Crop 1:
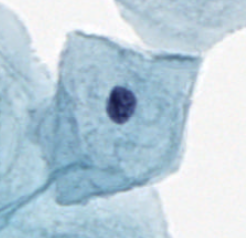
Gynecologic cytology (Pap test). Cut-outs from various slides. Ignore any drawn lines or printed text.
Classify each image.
This shows intermediate squamous cell(s).
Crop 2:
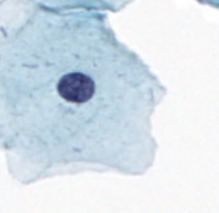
Intermediate squamous cell(s).
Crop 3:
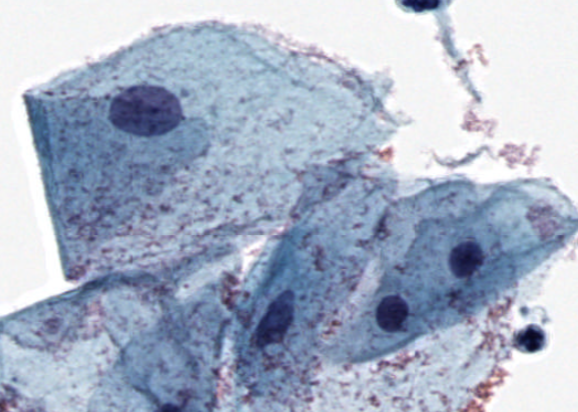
Interpretation: intermediate squamous cell(s).
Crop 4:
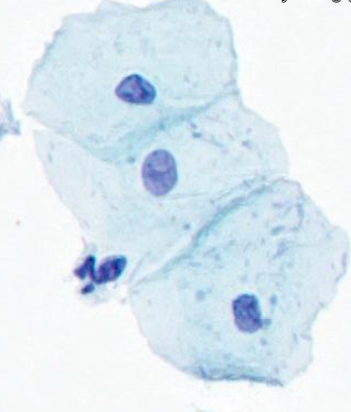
Intermediate squamous cell(s).